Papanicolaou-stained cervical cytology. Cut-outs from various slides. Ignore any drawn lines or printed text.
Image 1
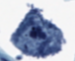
Gardnerella vaginalis. Category: organism.
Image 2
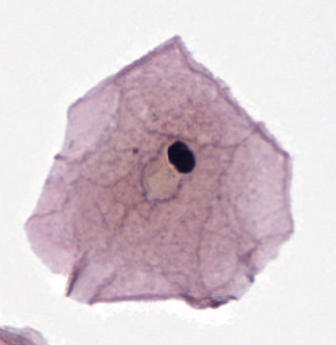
Read as superficial squamous cell(s).
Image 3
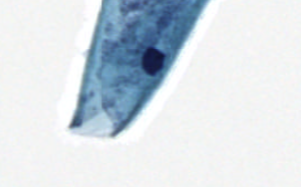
The finding here is Gardnerella vaginalis.
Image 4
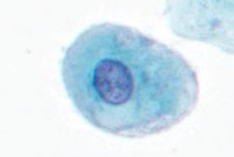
Read as squamous metaplasia.